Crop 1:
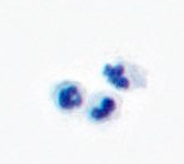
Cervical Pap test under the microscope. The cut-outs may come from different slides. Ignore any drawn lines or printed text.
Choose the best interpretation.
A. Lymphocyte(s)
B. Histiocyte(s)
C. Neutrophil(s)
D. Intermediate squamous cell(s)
C. Neutrophil(s)
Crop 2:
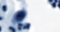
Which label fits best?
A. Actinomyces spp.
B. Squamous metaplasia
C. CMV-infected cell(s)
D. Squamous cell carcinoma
B. Squamous metaplasia
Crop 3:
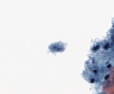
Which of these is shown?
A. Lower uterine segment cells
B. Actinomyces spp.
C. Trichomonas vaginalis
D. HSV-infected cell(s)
C. Trichomonas vaginalis